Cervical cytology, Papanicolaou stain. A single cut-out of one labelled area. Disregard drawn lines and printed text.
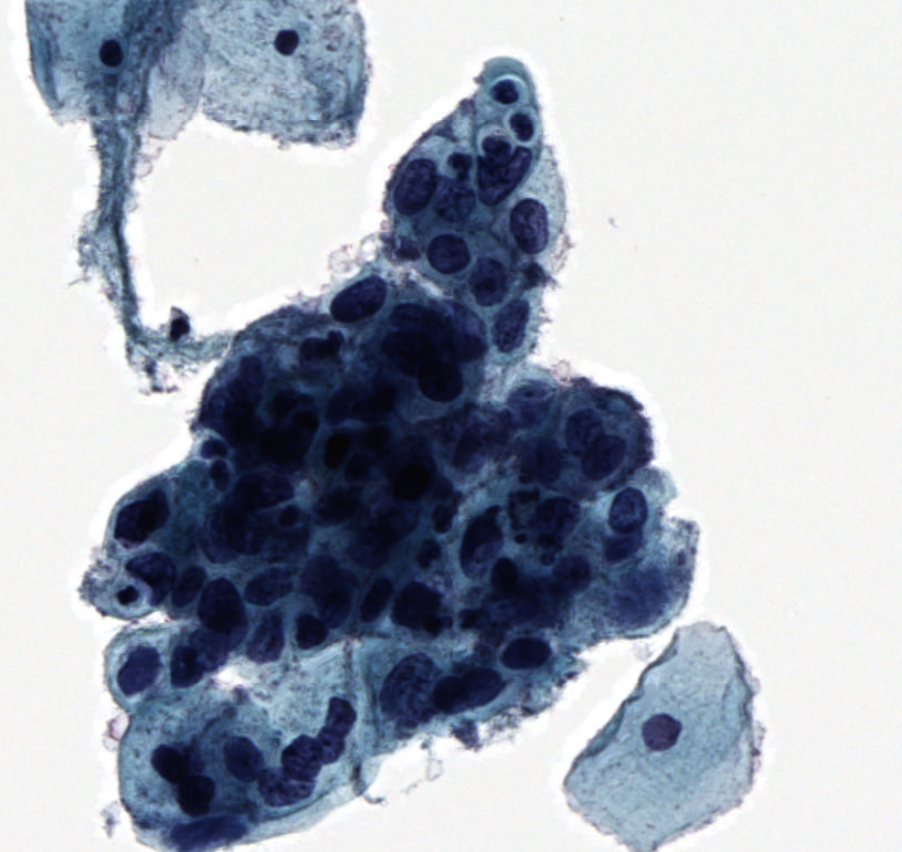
This shows high-grade squamous intraepithelial lesion (HSIL).